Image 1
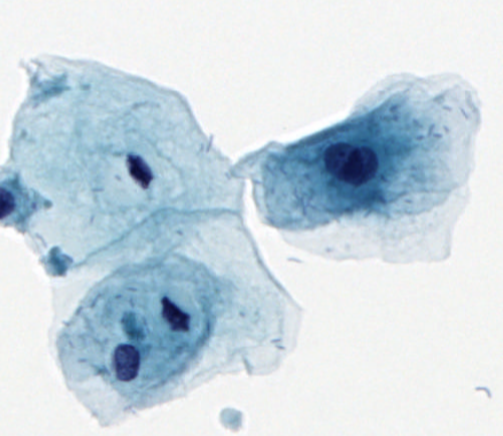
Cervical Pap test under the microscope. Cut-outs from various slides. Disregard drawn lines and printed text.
This shows intermediate squamous cell(s).
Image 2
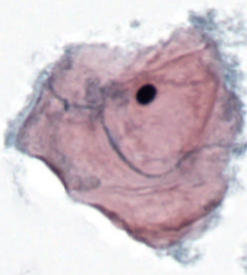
Read as superficial squamous cell(s).
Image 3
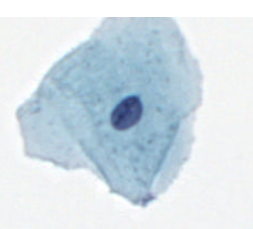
This shows intermediate squamous cell(s).
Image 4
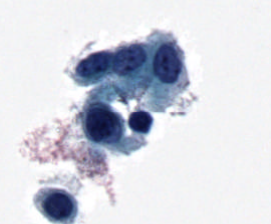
Interpretation: HSIL.
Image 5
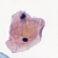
Interpretation: superficial squamous cell(s).